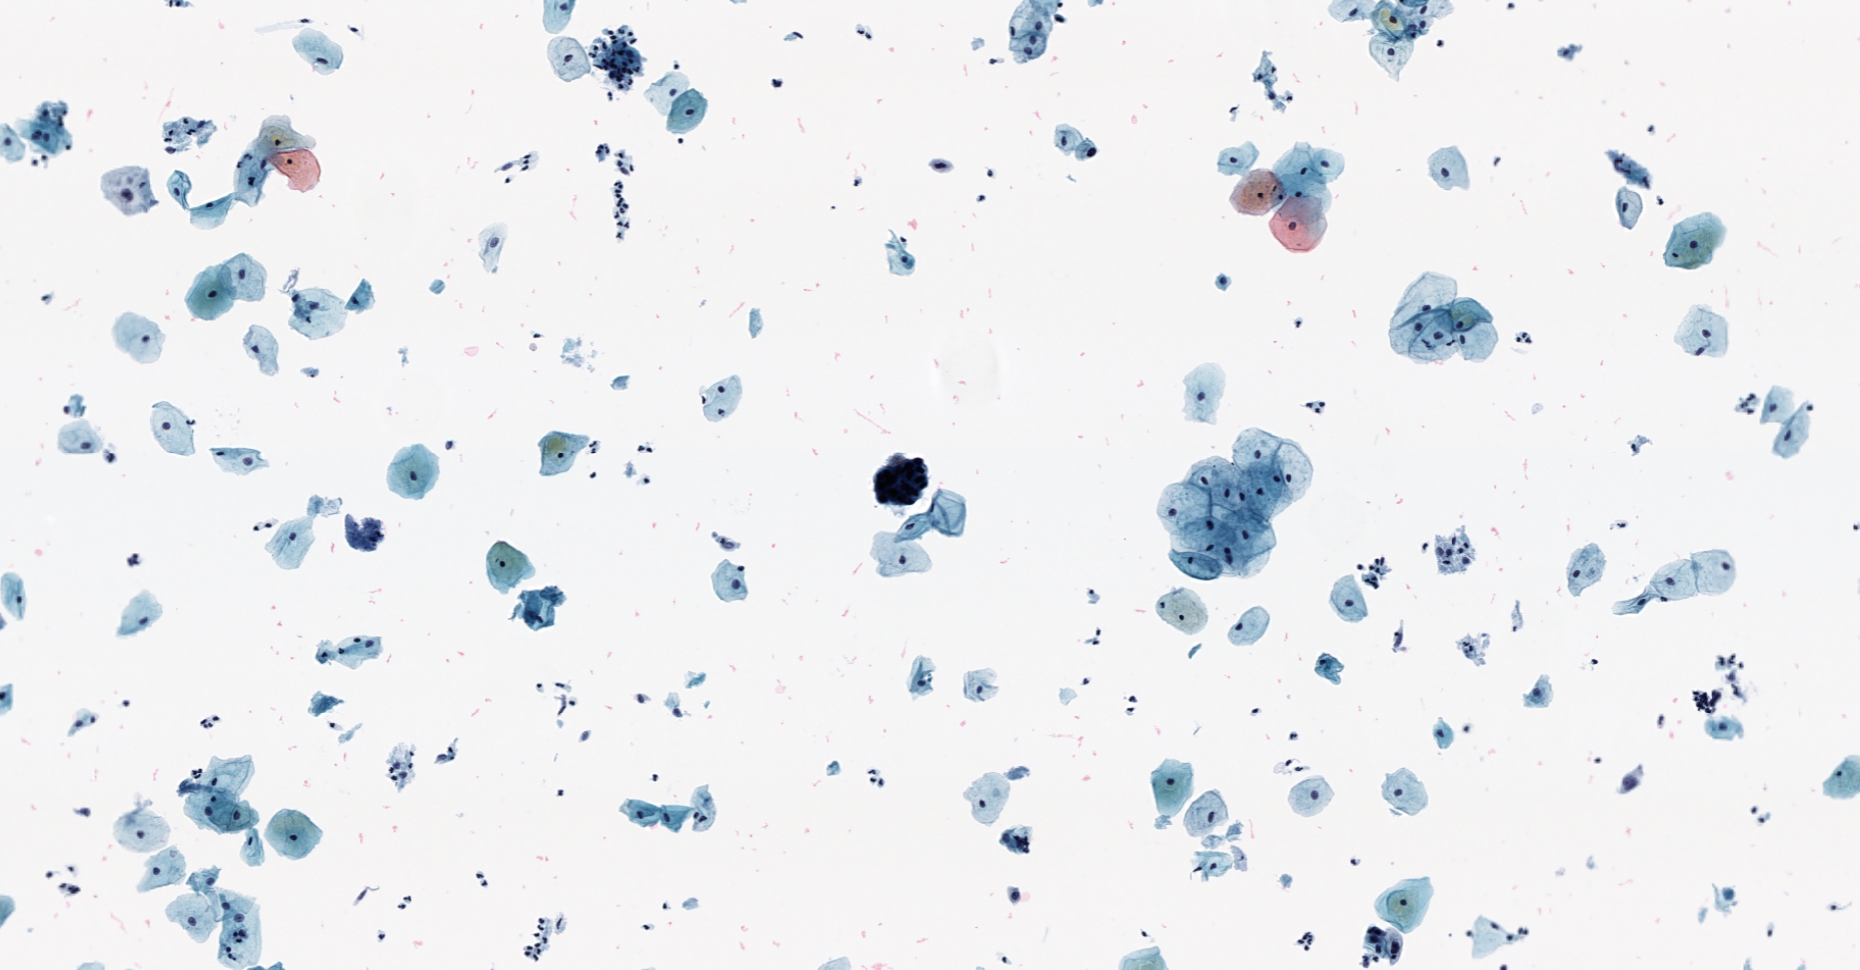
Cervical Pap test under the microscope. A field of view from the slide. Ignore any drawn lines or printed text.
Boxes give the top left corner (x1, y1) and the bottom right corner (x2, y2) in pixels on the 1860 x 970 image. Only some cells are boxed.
- x1=852, y1=436, x2=964, y2=560: HSIL